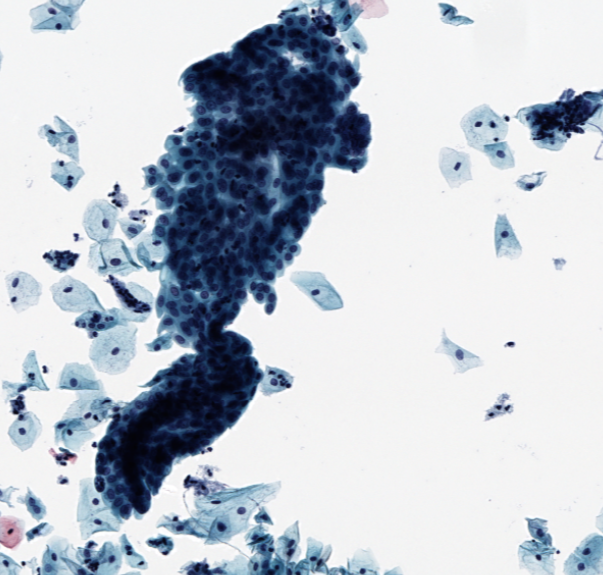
Cervical cytology, Papanicolaou stain.
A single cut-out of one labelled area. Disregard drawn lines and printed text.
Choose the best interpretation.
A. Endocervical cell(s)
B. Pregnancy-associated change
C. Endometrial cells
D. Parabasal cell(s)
A. Endocervical cell(s)